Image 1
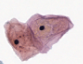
Pap test, light microscopy.
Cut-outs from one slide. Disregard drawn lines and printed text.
Seen here: superficial squamous cell(s) (category: normal cellular component).
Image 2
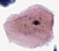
Superficial squamous cell(s). Category: normal cellular component.
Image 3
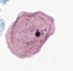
Seen here: superficial squamous cell(s) (category: normal cellular component).
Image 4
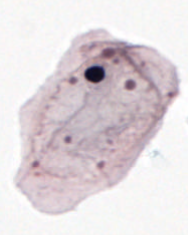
Superficial squamous cell(s). Category: normal cellular component.
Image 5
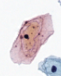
Superficial squamous cell(s). Category: normal cellular component.
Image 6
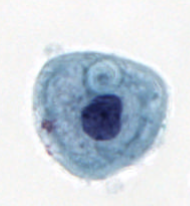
Low-grade squamous intraepithelial lesion (LSIL). Category: epithelial cell abnormality, squamous.
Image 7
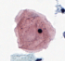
Read as superficial squamous cell(s).
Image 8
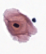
Seen here: superficial squamous cell(s) (category: normal cellular component).